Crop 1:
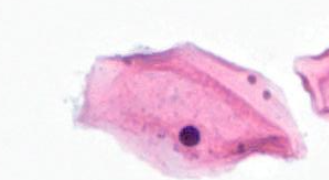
Cervical Pap test under the microscope.
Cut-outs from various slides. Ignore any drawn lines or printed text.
Superficial squamous cell(s).
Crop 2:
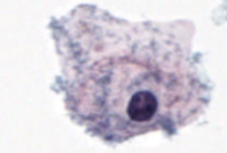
Superficial squamous cell(s). Category: normal cellular component.
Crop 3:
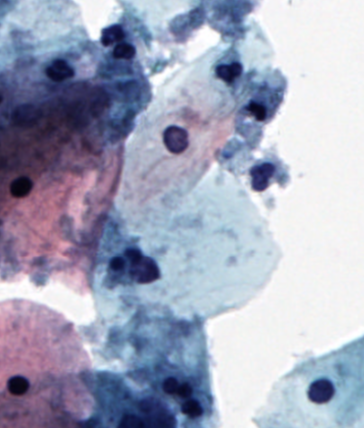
Read as shift in flora suggestive of bacterial vaginosis.